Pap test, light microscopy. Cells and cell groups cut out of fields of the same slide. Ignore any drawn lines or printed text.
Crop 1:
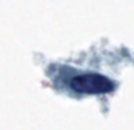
Finding: endocervical glandular cell(s)
Category: normal cellular component
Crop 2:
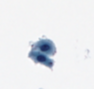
Finding: squamous metaplasia
Category: non-neoplastic finding
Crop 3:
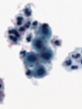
Finding: parabasal cell(s)
Category: normal cellular component
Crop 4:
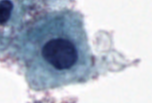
Finding: parabasal cell(s)
Category: normal cellular component
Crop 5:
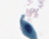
Finding: squamous metaplasia
Category: non-neoplastic finding
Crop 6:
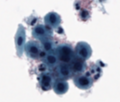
Finding: parabasal cell(s)
Category: normal cellular component
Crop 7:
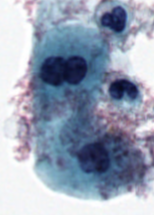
Finding: parabasal cell(s)
Category: normal cellular component
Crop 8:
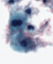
Finding: parabasal cell(s)
Category: normal cellular component